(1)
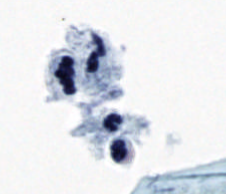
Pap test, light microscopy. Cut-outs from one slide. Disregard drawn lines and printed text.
{"finding": "neutrophil(s)"}
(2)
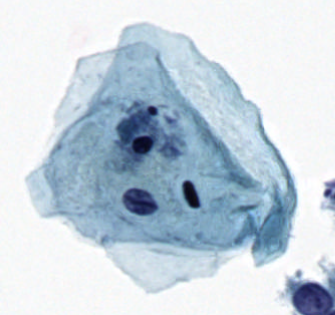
{"finding": "intermediate squamous cell(s)", "category": "normal cellular component"}
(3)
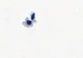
{"finding": "neutrophil(s)"}